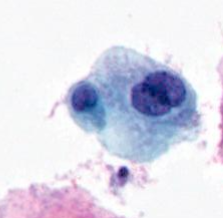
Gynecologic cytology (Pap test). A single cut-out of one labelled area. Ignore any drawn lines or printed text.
{"finding": "ASC-H", "category": "epithelial cell abnormality, squamous"}